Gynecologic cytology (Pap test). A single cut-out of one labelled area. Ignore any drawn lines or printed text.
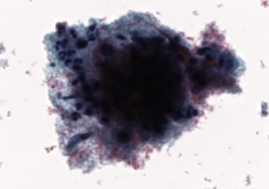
{"finding": "squamous cell carcinoma", "category": "epithelial cell abnormality, squamous"}